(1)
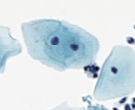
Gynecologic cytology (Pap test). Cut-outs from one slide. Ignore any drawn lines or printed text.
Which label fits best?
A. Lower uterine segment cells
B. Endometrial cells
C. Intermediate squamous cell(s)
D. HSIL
C. Intermediate squamous cell(s)
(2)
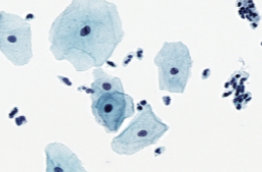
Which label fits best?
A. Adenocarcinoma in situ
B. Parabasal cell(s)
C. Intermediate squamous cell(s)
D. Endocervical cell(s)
C. Intermediate squamous cell(s)
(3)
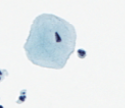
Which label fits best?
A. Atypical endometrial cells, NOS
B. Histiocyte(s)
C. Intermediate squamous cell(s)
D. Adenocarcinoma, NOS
C. Intermediate squamous cell(s)